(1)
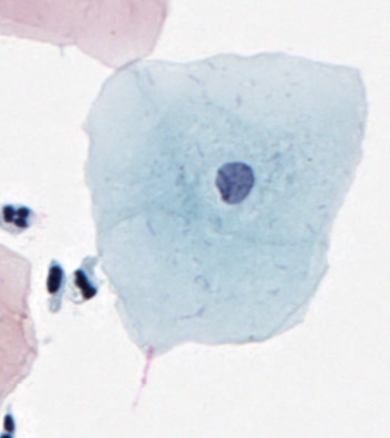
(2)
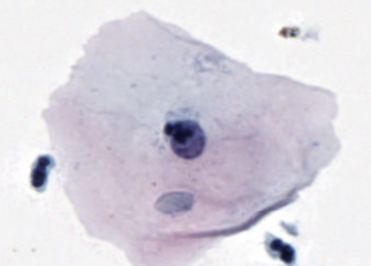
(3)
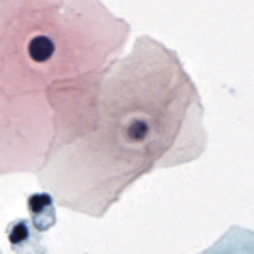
Papanicolaou-stained cervical cytology.
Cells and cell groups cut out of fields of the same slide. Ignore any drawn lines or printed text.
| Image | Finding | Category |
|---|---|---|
| 1 | intermediate squamous cell(s) | normal cellular component |
| 2 | intermediate squamous cell(s) | normal cellular component |
| 3 | superficial squamous cell(s) | normal cellular component |